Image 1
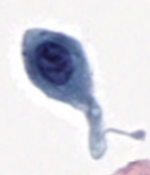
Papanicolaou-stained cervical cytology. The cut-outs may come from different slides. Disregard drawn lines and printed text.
Read as squamous metaplasia.
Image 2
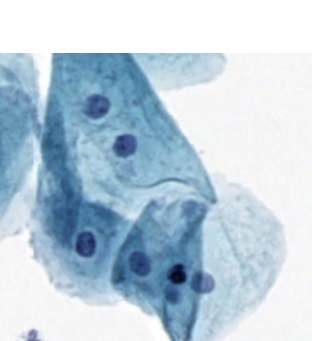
Read as intermediate squamous cell(s).
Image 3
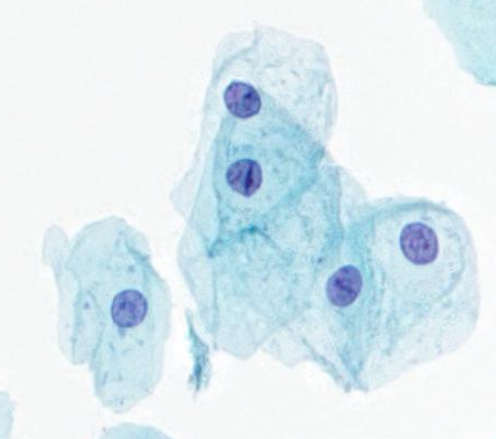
Intermediate squamous cell(s). Category: normal cellular component.
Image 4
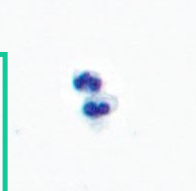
This shows polymorphonuclear neutrophil(s).
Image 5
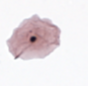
Superficial squamous cell(s). Category: normal cellular component.
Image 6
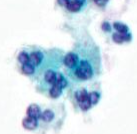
Read as polymorphonuclear neutrophil(s).
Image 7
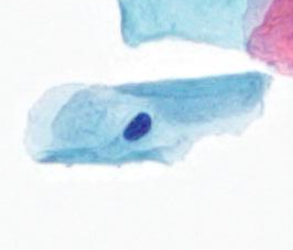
Seen here: intermediate squamous cell(s) (category: normal cellular component).
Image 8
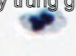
The finding here is polymorphonuclear neutrophil(s).